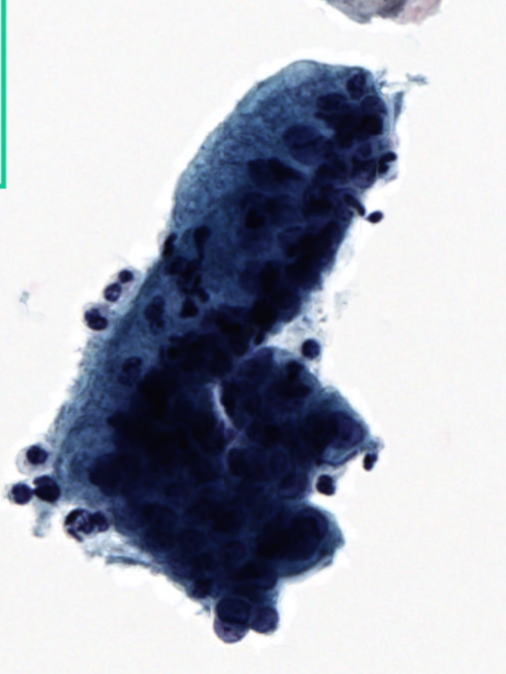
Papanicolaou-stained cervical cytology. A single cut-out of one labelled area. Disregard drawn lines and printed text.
Endocervical glandular cell(s). Category: normal cellular component.